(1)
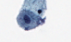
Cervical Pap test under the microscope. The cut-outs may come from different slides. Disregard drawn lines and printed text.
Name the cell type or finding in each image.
Read as parabasal cell(s).
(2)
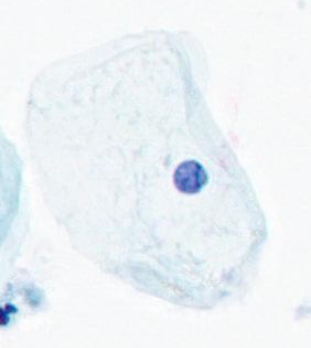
The finding here is intermediate squamous cell(s).
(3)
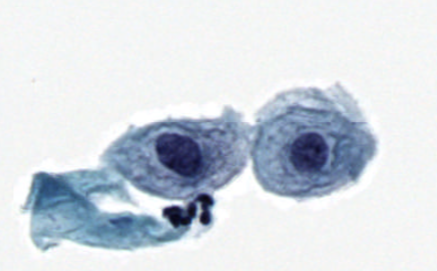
Read as parabasal cell(s).
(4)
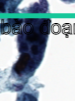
The finding here is atypical endocervical cells, favor neoplastic.
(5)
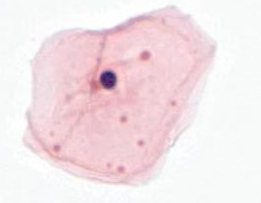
Read as superficial squamous cell(s).
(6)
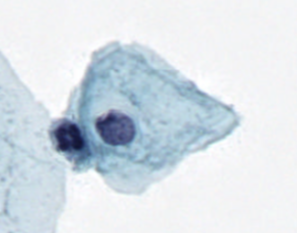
Seen here: intermediate squamous cell(s) (category: normal cellular component).
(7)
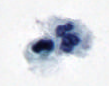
Interpretation: neutrophil(s).
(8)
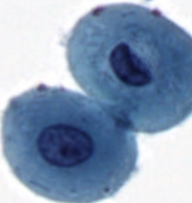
Seen here: parabasal cell(s) (category: normal cellular component).